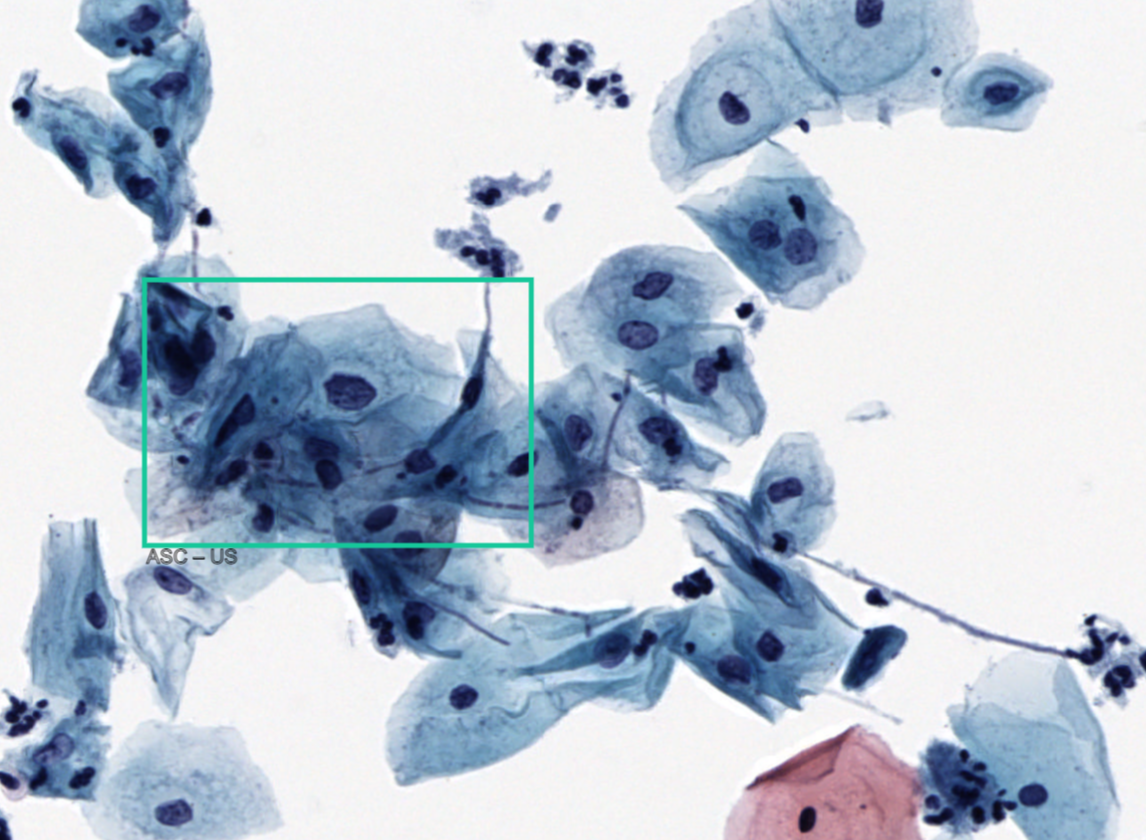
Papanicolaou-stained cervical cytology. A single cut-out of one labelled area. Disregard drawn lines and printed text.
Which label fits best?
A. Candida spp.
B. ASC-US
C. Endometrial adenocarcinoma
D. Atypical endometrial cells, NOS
A. Candida spp.